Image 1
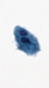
Cervical Pap test under the microscope.
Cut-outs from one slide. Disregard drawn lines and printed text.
Interpretation: squamous metaplasia.
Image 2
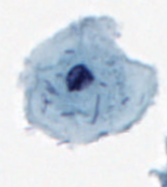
Interpretation: intermediate squamous cell(s).
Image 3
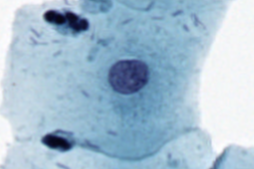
Seen here: intermediate squamous cell(s) (category: normal cellular component).
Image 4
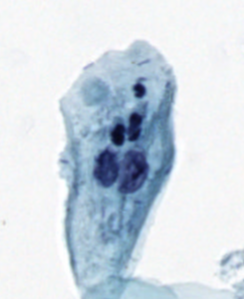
Read as intermediate squamous cell(s).
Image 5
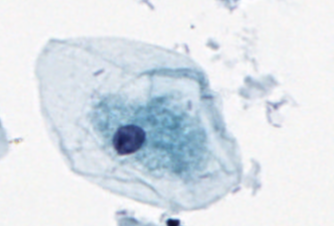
Intermediate squamous cell(s).